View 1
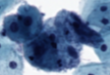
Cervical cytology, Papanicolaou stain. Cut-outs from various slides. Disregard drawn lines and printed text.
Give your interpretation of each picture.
The finding here is shift in flora suggestive of bacterial vaginosis.
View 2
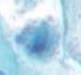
Interpretation: Trichomonas vaginalis.
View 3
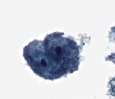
Interpretation: shift in flora suggestive of bacterial vaginosis.
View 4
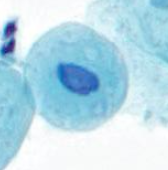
The finding here is parabasal cell(s).